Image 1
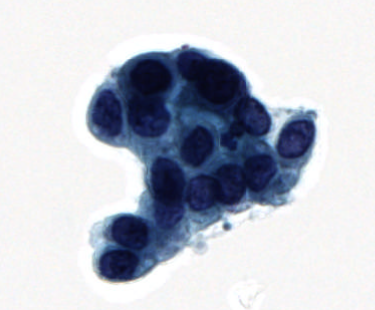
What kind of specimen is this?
Gynecologic cytology (Pap test).
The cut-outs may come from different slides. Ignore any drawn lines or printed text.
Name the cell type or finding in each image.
Squamous metaplasia.
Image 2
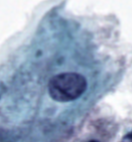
This shows intermediate squamous cell(s).